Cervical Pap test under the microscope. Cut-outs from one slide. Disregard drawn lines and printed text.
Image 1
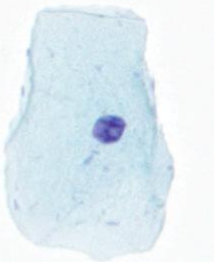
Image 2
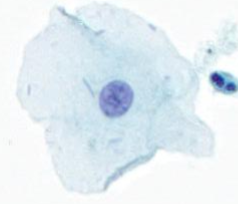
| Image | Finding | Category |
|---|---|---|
| 1 | intermediate squamous cell(s) | normal cellular component |
| 2 | intermediate squamous cell(s) | normal cellular component |